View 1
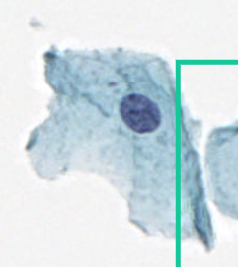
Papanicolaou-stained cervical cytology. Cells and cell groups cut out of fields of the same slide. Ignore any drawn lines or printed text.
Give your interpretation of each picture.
This shows intermediate squamous cell(s).
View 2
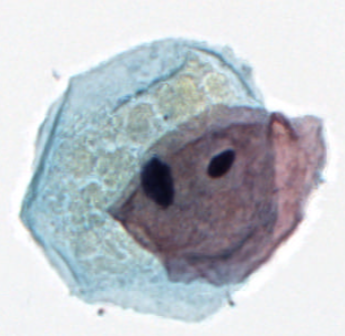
Read as superficial squamous cell(s).
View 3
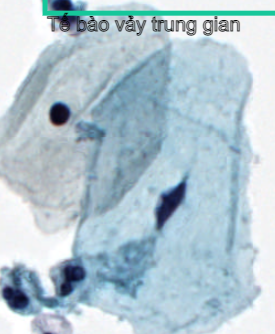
This shows intermediate squamous cell(s).
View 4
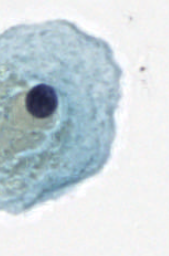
Seen here: intermediate squamous cell(s) (category: normal cellular component).
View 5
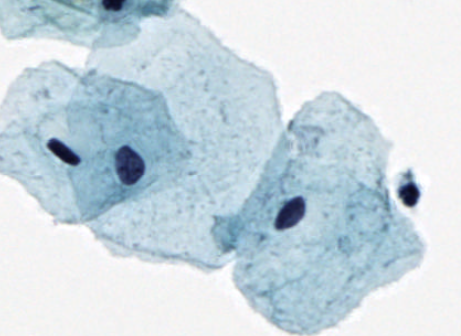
Read as intermediate squamous cell(s).